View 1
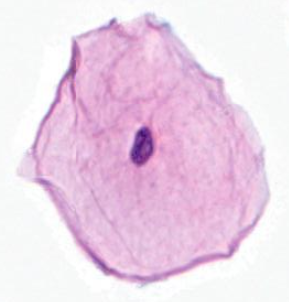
Cervical Pap test under the microscope.
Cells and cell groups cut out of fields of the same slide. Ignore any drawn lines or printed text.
{"finding": "superficial squamous cell(s)", "category": "normal cellular component"}
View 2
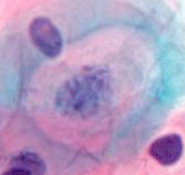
{"finding": "ASC-US", "category": "epithelial cell abnormality, squamous"}
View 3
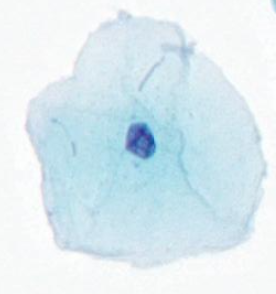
{"finding": "intermediate squamous cell(s)", "category": "normal cellular component"}
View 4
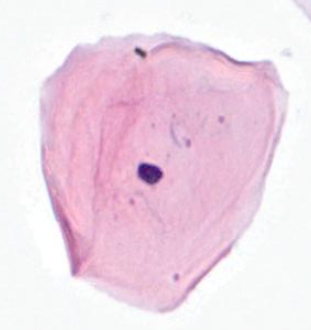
{"finding": "superficial squamous cell(s)", "category": "normal cellular component"}
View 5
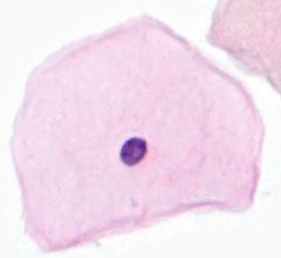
{"finding": "superficial squamous cell(s)", "category": "normal cellular component"}